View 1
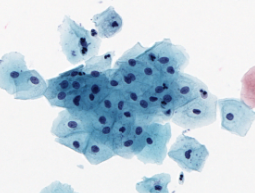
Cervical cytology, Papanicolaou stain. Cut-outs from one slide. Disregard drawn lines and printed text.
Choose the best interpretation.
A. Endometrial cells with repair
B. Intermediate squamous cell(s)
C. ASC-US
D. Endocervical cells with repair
B. Intermediate squamous cell(s)
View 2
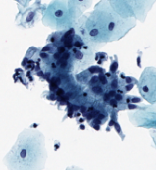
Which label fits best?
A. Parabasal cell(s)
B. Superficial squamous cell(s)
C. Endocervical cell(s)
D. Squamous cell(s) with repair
C. Endocervical cell(s)
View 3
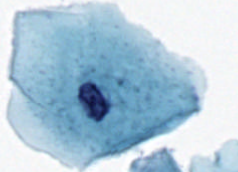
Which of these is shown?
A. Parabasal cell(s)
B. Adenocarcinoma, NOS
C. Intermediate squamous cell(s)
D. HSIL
C. Intermediate squamous cell(s)